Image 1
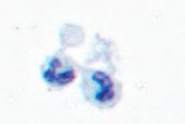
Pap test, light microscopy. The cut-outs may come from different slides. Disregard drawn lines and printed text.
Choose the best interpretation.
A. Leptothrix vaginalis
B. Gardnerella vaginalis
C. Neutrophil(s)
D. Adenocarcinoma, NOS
C. Neutrophil(s)
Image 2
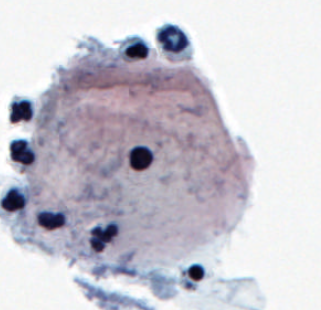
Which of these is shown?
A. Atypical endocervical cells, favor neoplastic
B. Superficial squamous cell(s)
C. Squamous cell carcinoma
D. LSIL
B. Superficial squamous cell(s)
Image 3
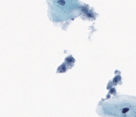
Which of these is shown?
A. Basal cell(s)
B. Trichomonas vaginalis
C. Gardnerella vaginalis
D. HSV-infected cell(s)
B. Trichomonas vaginalis